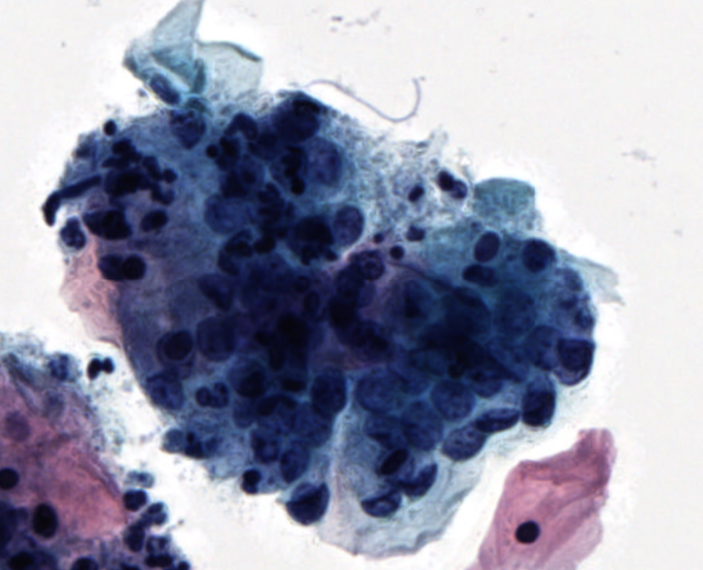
Papanicolaou-stained cervical cytology.
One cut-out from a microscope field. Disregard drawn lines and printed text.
Finding: endocervical glandular cell(s)
Category: normal cellular component